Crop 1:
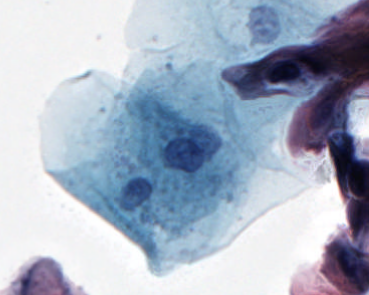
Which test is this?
Cervical Pap test under the microscope.
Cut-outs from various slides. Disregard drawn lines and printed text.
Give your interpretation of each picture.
Intermediate squamous cell(s). Category: normal cellular component.
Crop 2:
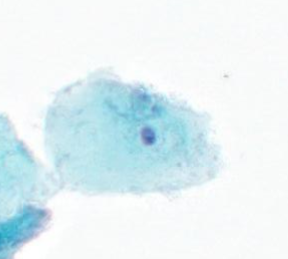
Seen here: shift in flora suggestive of bacterial vaginosis (category: organism).
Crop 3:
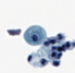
This shows squamous metaplasia.
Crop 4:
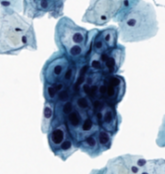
LSIL.